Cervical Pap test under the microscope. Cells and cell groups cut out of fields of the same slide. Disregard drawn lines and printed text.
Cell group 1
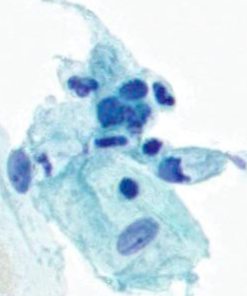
Finding: intermediate squamous cell(s)
Category: normal cellular component
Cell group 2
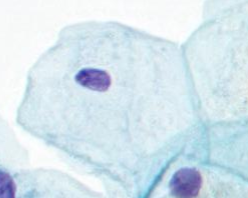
Finding: intermediate squamous cell(s)
Category: normal cellular component
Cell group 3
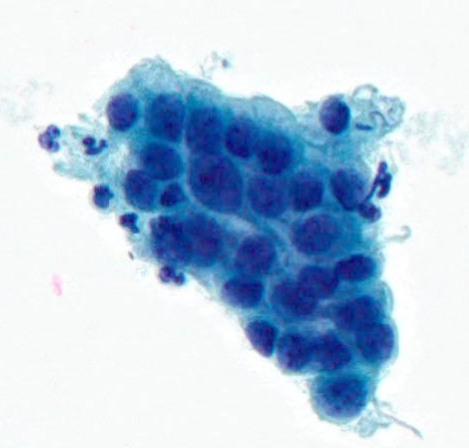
Finding: adenocarcinoma in situ (AIS)
Category: epithelial cell abnormality, glandular